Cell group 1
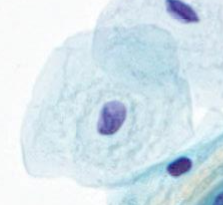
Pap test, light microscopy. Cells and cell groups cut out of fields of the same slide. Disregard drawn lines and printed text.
Finding: intermediate squamous cell(s)
Category: normal cellular component
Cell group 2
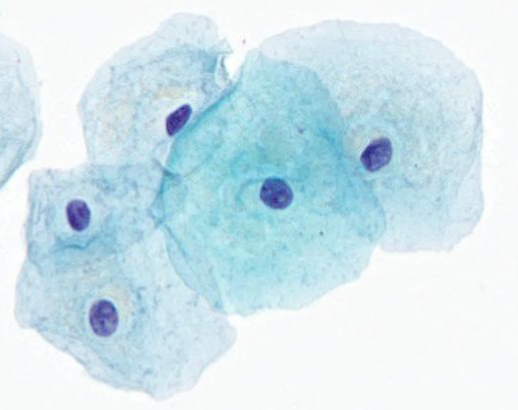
Finding: intermediate squamous cell(s)
Category: normal cellular component
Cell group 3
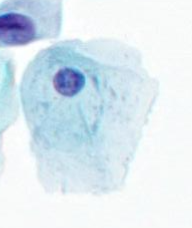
Finding: intermediate squamous cell(s)
Category: normal cellular component
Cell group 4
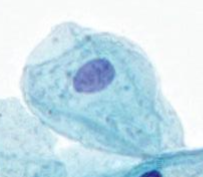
Finding: intermediate squamous cell(s)
Category: normal cellular component